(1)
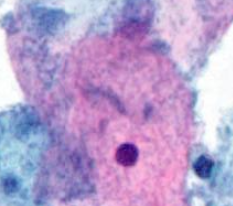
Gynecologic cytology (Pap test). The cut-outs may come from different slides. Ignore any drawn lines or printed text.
Finding: Gardnerella vaginalis
Category: organism
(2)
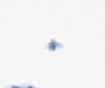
Finding: Trichomonas vaginalis
Category: organism
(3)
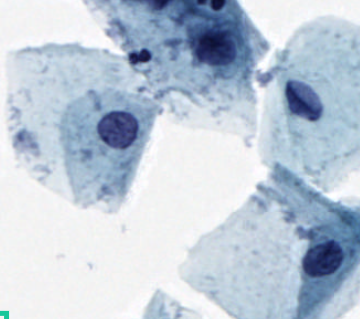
Finding: intermediate squamous cell(s)
Category: normal cellular component